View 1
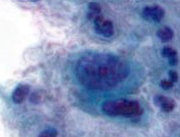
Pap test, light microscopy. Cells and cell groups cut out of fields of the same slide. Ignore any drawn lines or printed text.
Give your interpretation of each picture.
Read as HSIL.
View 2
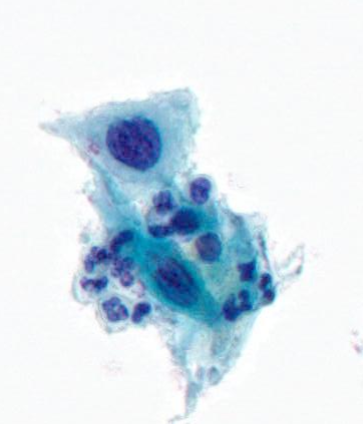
The finding here is ASC-H.
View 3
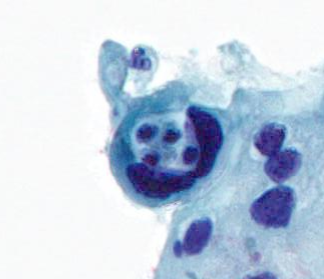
This shows squamous cell carcinoma.
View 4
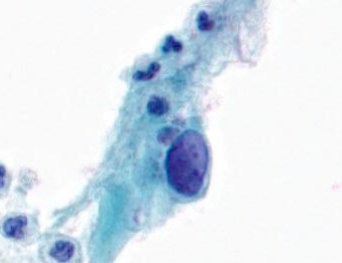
The finding here is ASC-H.
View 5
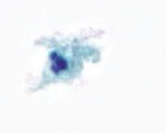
This shows neutrophil(s).